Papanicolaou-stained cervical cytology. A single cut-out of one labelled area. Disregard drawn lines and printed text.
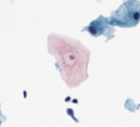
Read as squamous cell(s) with a perinuclear halo.